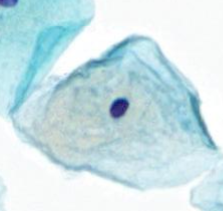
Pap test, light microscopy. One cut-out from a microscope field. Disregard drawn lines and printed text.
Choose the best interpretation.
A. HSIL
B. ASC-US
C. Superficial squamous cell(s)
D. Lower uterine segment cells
C. Superficial squamous cell(s)